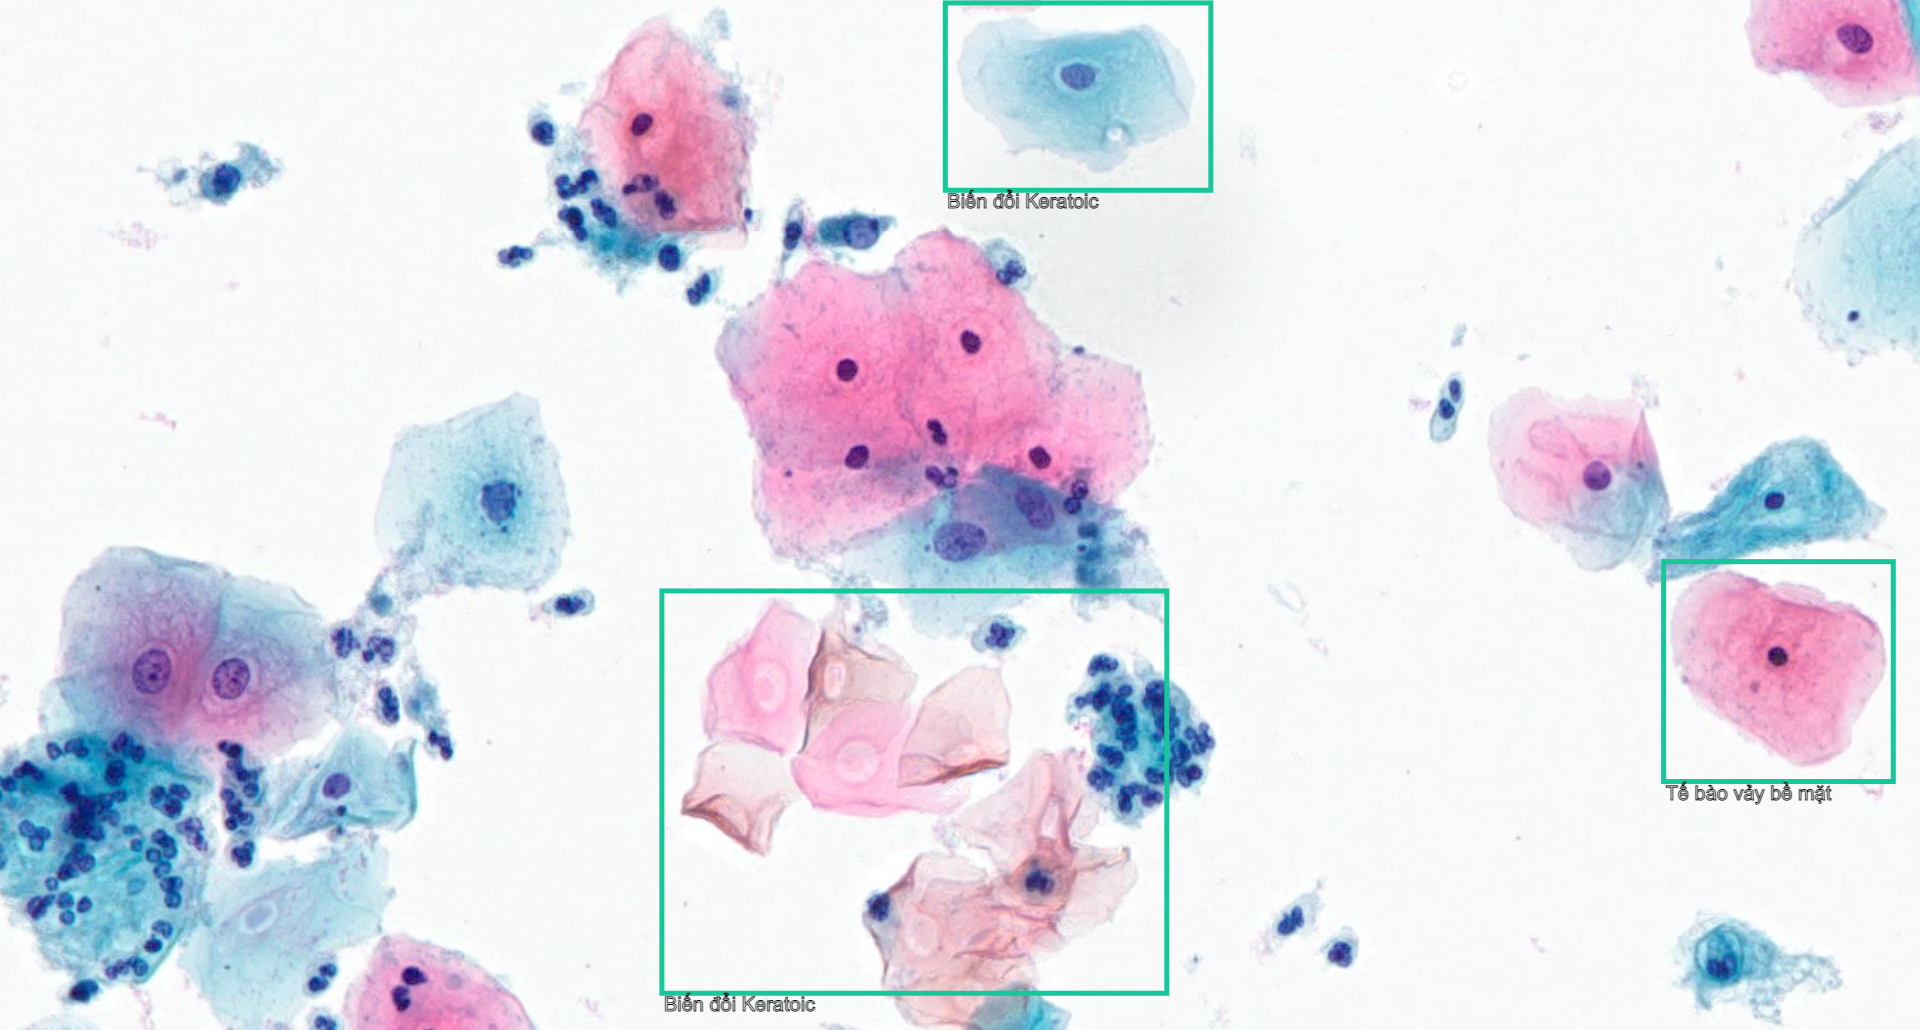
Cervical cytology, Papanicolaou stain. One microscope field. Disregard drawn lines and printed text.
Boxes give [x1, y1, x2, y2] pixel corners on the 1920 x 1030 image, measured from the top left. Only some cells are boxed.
- [662, 591, 1167, 993]: superficial squamous cell(s)
- [945, 3, 1211, 190]: intermediate squamous cell(s)
- [1664, 562, 1893, 782]: superficial squamous cell(s)